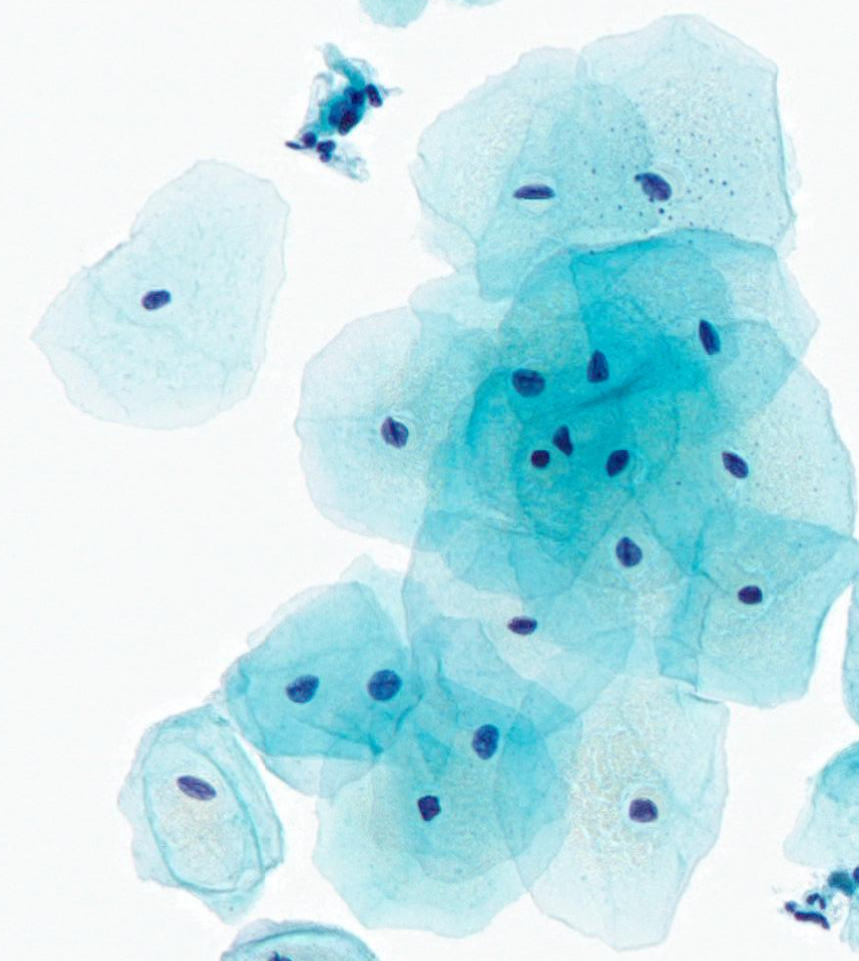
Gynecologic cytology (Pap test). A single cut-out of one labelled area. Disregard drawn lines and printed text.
Finding: intermediate squamous cell(s)
Category: normal cellular component